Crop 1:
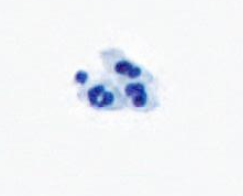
Gynecologic cytology (Pap test).
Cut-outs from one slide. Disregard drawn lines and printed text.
Polymorphonuclear neutrophil(s).
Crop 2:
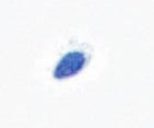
This shows histiocyte(s).
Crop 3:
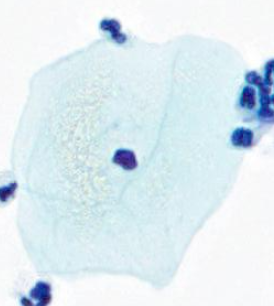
Seen here: superficial squamous cell(s) (category: normal cellular component).
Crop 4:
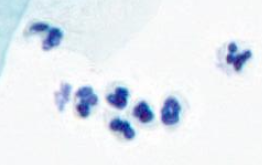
Interpretation: polymorphonuclear neutrophil(s).
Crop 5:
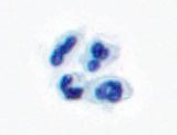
Polymorphonuclear neutrophil(s).